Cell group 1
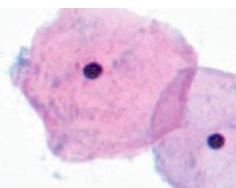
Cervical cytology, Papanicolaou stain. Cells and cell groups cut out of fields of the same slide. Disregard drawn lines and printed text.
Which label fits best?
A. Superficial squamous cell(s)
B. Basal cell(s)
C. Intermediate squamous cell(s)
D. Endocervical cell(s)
A. Superficial squamous cell(s)
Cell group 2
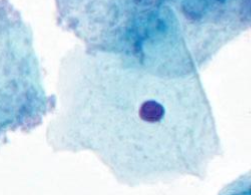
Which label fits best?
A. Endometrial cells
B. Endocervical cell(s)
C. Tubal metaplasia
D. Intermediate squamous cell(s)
D. Intermediate squamous cell(s)
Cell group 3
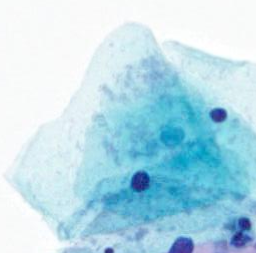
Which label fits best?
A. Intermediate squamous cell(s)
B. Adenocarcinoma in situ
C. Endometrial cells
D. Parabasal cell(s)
A. Intermediate squamous cell(s)